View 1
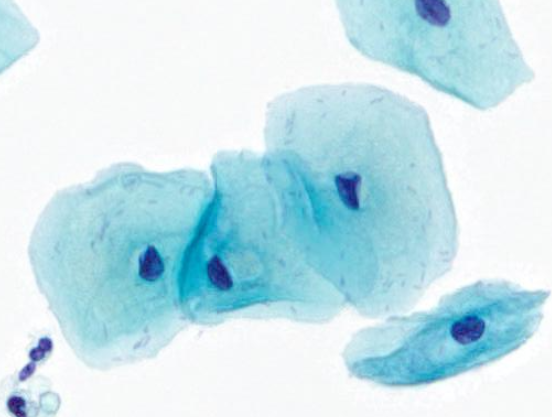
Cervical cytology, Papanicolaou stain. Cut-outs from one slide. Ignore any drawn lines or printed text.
Finding: intermediate squamous cell(s)
Category: normal cellular component
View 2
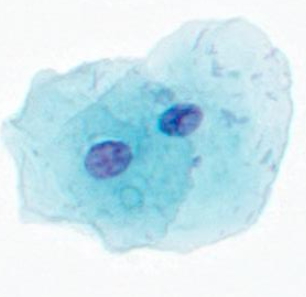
Finding: intermediate squamous cell(s)
Category: normal cellular component
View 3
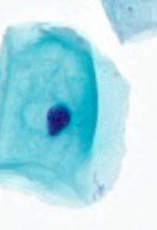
Finding: superficial squamous cell(s)
Category: normal cellular component
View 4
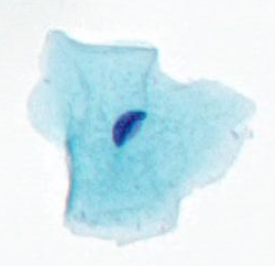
Finding: superficial squamous cell(s)
Category: normal cellular component
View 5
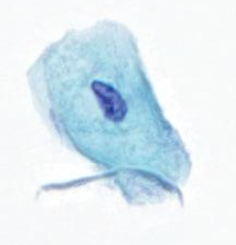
Finding: intermediate squamous cell(s)
Category: normal cellular component
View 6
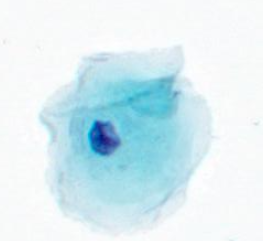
Finding: intermediate squamous cell(s)
Category: normal cellular component